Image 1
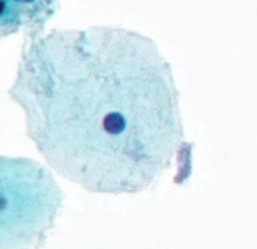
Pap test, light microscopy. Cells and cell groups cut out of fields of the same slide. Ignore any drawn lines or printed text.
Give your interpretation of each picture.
This shows superficial squamous cell(s).
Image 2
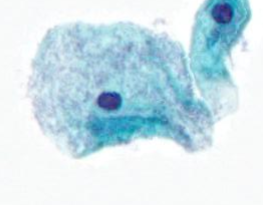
Gardnerella vaginalis (shift in flora suggestive of bacterial vaginosis). Category: organism.
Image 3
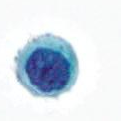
High-grade squamous intraepithelial lesion (HSIL). Category: epithelial cell abnormality, squamous.
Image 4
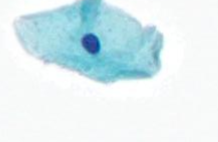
Interpretation: intermediate squamous cell(s).
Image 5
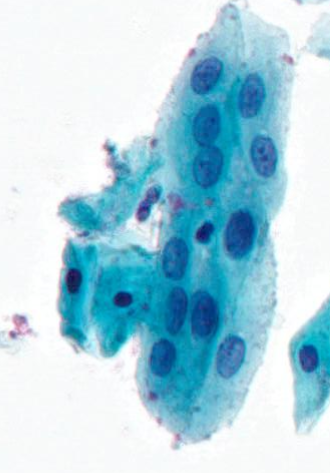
Squamous metaplasia.